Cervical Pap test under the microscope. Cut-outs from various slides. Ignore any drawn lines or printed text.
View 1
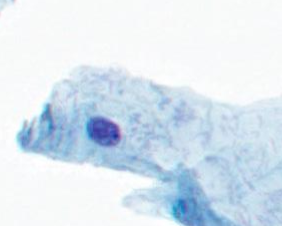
Atypical squamous cells of undetermined significance (ASC-US).
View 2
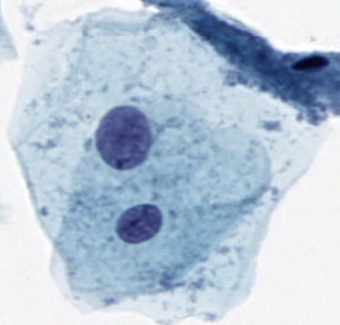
Interpretation: intermediate squamous cell(s).
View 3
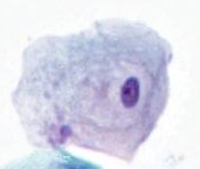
Read as intermediate squamous cell(s).
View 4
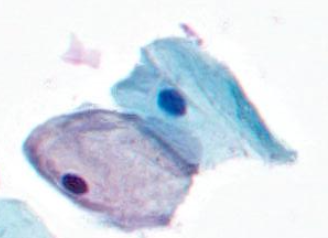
This shows superficial squamous cell(s).
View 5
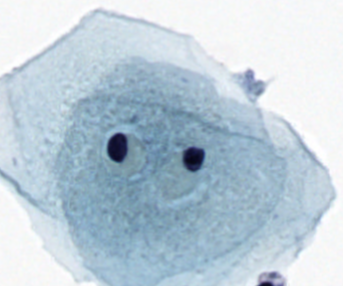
Superficial squamous cell(s).
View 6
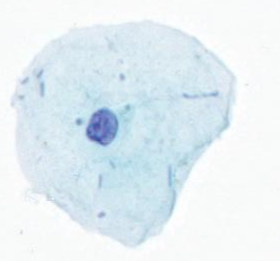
Intermediate squamous cell(s). Category: normal cellular component.